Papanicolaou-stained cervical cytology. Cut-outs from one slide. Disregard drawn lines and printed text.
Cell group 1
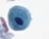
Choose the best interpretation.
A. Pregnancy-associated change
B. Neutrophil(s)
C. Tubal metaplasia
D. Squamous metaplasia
D. Squamous metaplasia
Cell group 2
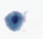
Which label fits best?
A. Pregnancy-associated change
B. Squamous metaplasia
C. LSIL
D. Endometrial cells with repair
B. Squamous metaplasia